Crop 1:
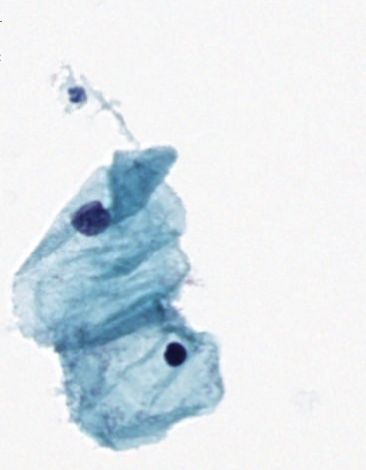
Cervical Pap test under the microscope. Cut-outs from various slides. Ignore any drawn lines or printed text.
Intermediate squamous cell(s). Category: normal cellular component.
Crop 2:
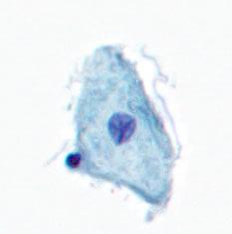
Intermediate squamous cell(s).
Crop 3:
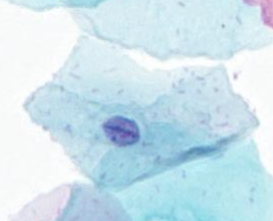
This shows intermediate squamous cell(s).
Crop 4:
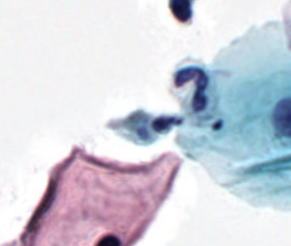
The finding here is superficial squamous cell(s).